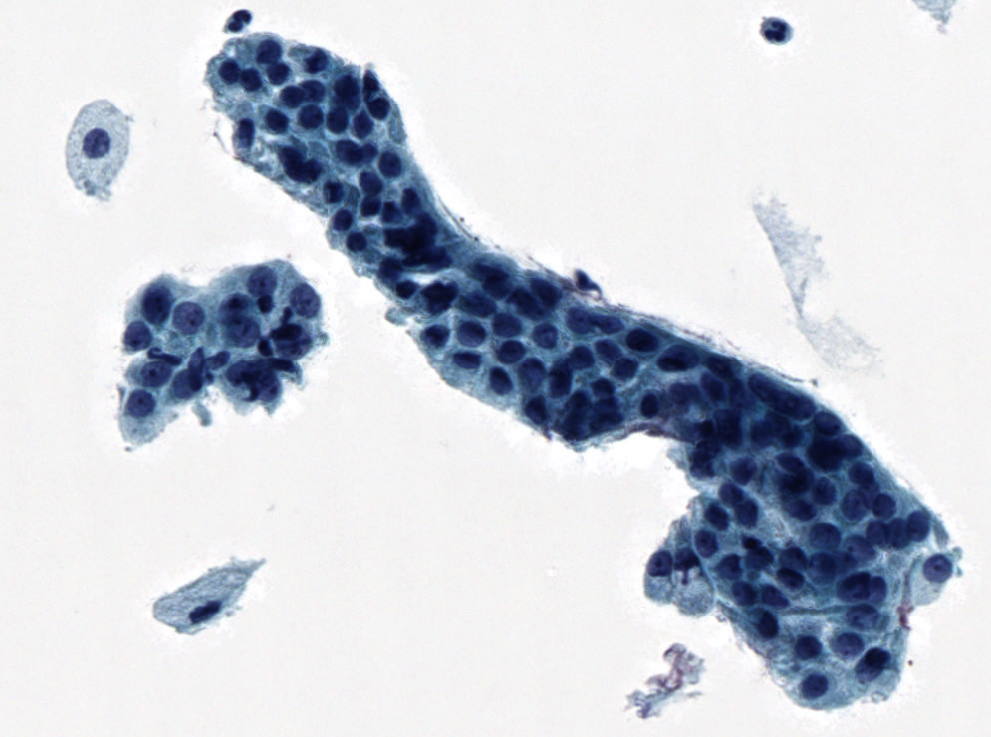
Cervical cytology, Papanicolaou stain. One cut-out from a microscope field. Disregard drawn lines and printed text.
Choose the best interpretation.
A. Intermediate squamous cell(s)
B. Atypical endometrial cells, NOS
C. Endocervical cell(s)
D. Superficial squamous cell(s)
C. Endocervical cell(s)